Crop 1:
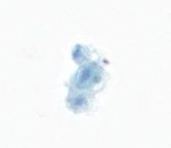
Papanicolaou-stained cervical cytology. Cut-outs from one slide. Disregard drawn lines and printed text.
Finding: Trichomonas vaginalis
Category: organism
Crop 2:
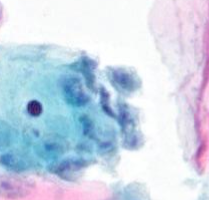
Finding: Trichomonas vaginalis
Category: organism
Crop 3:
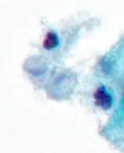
Finding: Trichomonas vaginalis
Category: organism
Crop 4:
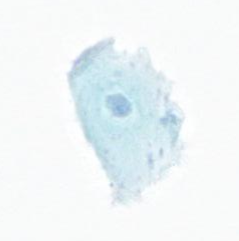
Finding: superficial squamous cell(s)
Category: normal cellular component